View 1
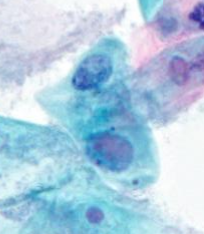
Papanicolaou-stained cervical cytology.
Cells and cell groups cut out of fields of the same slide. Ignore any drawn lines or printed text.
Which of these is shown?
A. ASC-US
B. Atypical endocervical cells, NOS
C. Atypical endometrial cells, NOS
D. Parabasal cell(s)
A. ASC-US
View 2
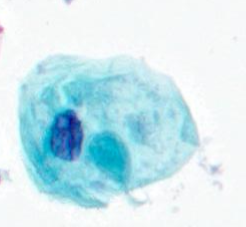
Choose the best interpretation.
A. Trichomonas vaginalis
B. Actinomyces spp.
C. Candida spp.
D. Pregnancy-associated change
A. Trichomonas vaginalis